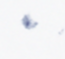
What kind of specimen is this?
Papanicolaou-stained cervical cytology.
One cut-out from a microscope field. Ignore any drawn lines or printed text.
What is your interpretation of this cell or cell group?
Seen here: Trichomonas vaginalis (category: organism).